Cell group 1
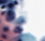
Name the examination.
Papanicolaou-stained cervical cytology.
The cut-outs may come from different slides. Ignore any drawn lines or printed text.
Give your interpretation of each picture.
Read as Trichomonas vaginalis.
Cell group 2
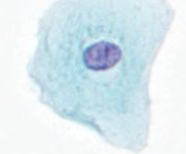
The finding here is intermediate squamous cell(s).
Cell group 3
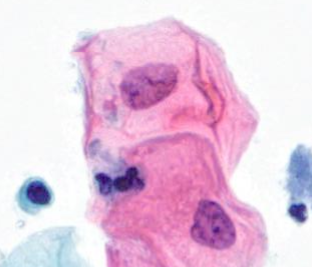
This shows ASC-US.
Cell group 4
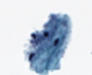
Seen here: shift in flora suggestive of bacterial vaginosis (category: organism).